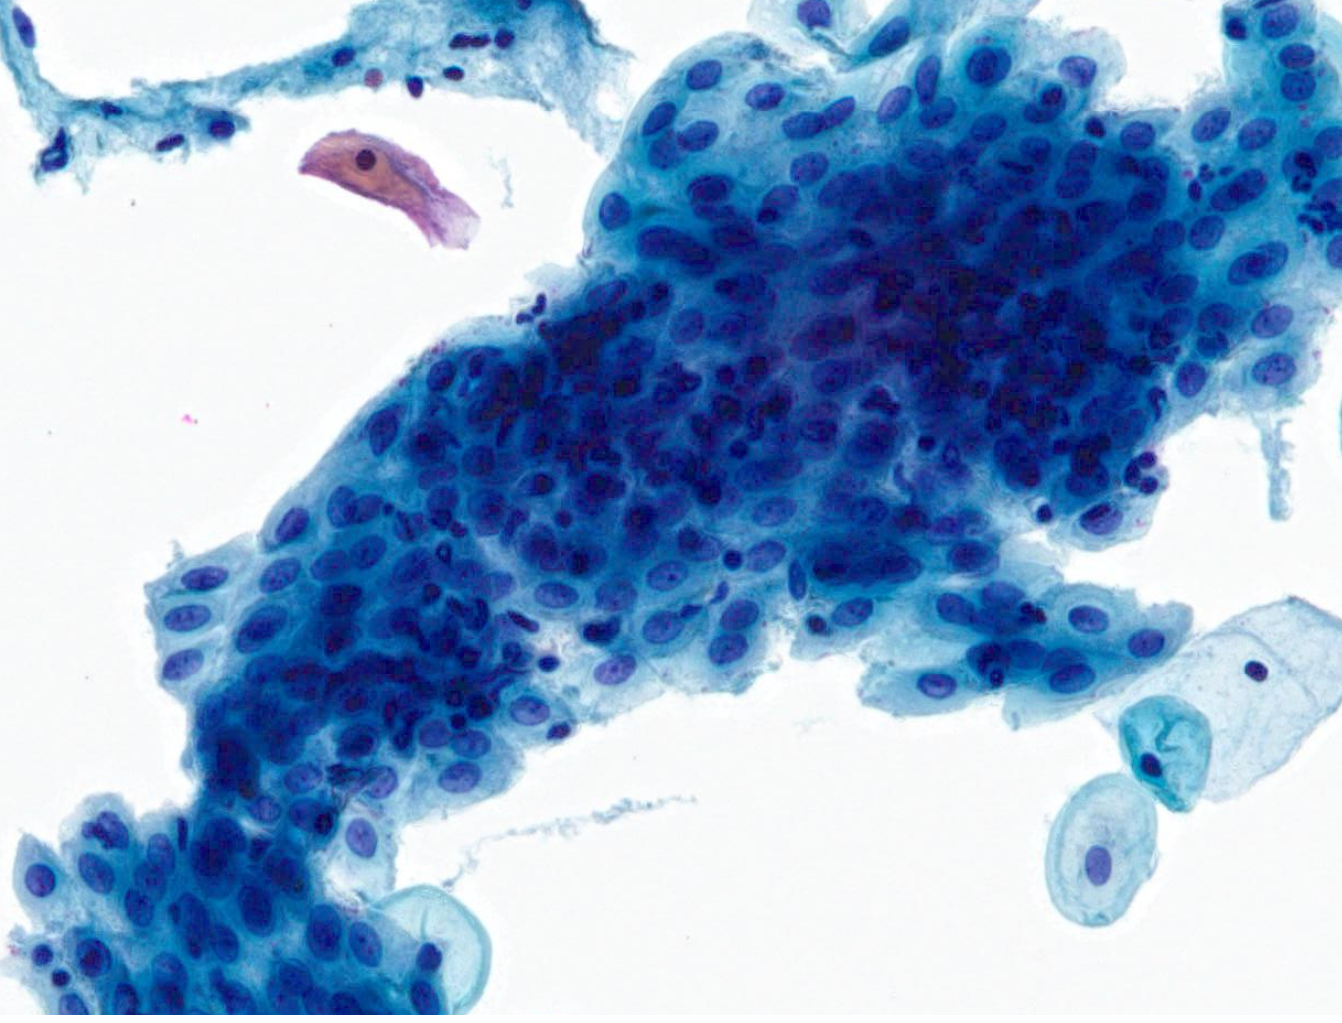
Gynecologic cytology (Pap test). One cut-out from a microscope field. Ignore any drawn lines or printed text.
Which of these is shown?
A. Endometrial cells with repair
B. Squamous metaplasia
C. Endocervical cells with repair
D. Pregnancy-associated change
B. Squamous metaplasia